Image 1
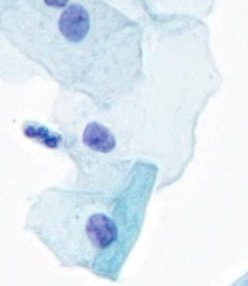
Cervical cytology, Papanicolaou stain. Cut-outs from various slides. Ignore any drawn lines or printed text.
Finding: intermediate squamous cell(s)
Category: normal cellular component
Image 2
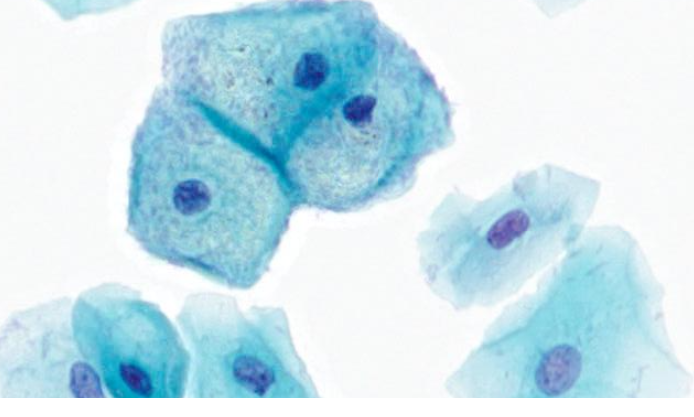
Finding: intermediate squamous cell(s)
Category: normal cellular component
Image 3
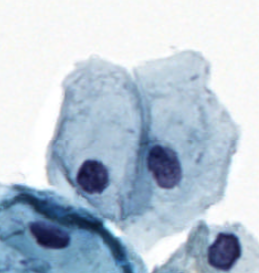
Finding: intermediate squamous cell(s)
Category: normal cellular component
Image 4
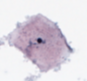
Finding: superficial squamous cell(s)
Category: normal cellular component
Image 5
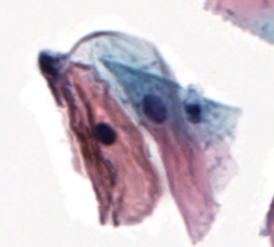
Finding: superficial squamous cell(s)
Category: normal cellular component
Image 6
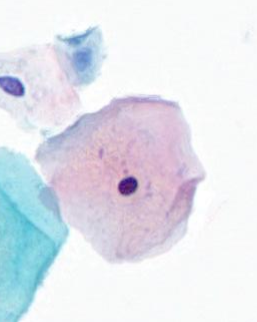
Finding: superficial squamous cell(s)
Category: normal cellular component